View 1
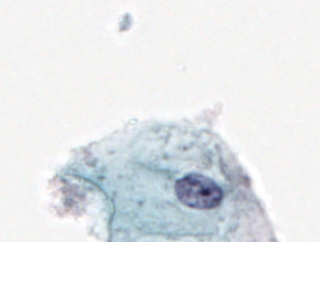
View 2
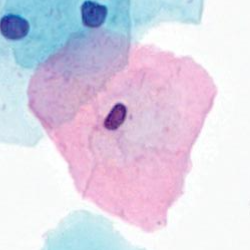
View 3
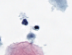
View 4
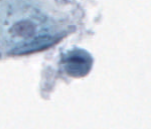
Papanicolaou-stained cervical cytology.
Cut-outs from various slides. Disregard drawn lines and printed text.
View 1: intermediate squamous cell(s)
View 2: superficial squamous cell(s)
View 3: Trichomonas vaginalis
View 4: Trichomonas vaginalis